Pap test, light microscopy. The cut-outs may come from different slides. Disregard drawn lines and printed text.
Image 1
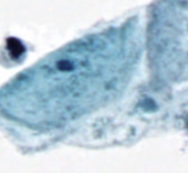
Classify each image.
Interpretation: superficial squamous cell(s).
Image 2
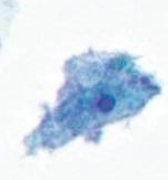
Read as shift in flora suggestive of bacterial vaginosis.
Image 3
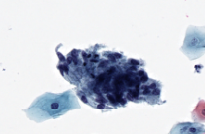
Endocervical glandular cell(s). Category: normal cellular component.
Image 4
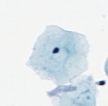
Superficial squamous cell(s). Category: normal cellular component.